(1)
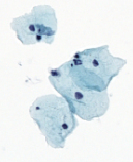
Pap test, light microscopy.
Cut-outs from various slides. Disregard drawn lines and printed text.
Interpretation: intermediate squamous cell(s).
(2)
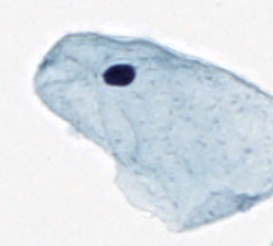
Seen here: superficial squamous cell(s) (category: normal cellular component).
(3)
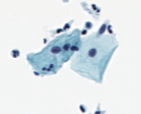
Intermediate squamous cell(s). Category: normal cellular component.
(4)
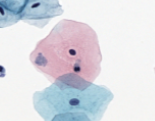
Interpretation: superficial squamous cell(s).